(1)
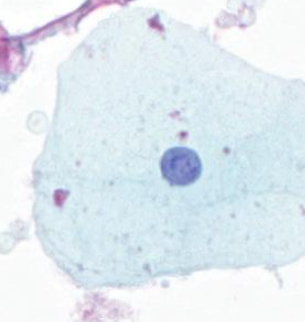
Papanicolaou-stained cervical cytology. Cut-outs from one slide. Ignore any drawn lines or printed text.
Interpretation: intermediate squamous cell(s).
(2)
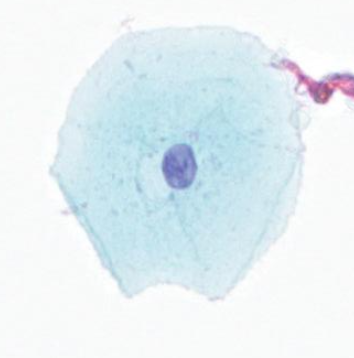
The finding here is intermediate squamous cell(s).
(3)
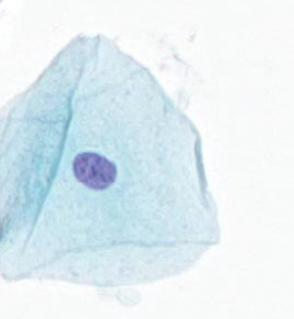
Intermediate squamous cell(s).
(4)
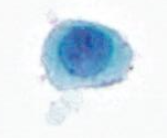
Read as squamous metaplasia.
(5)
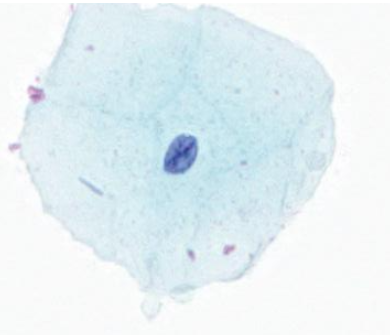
Seen here: intermediate squamous cell(s) (category: normal cellular component).
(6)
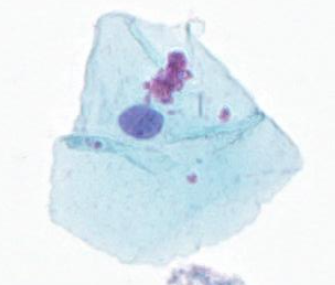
Intermediate squamous cell(s).
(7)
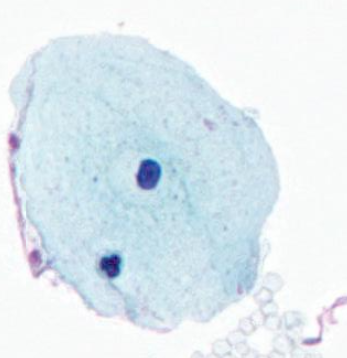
Seen here: superficial squamous cell(s) (category: normal cellular component).
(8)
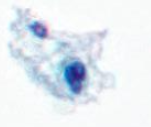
The finding here is neutrophil(s).